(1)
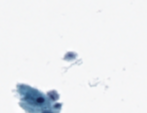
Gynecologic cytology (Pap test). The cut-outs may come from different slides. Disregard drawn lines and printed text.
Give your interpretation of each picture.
The finding here is Trichomonas vaginalis.
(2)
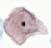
Seen here: superficial squamous cell(s) (category: normal cellular component).
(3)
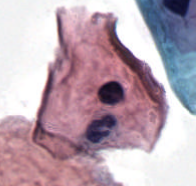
The finding here is superficial squamous cell(s).
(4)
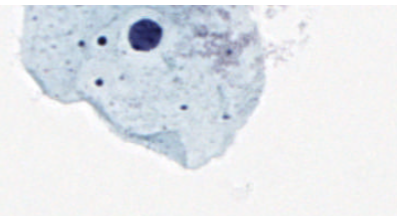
The finding here is intermediate squamous cell(s).
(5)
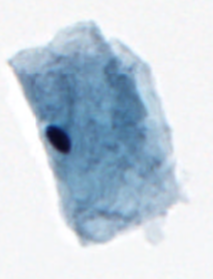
Interpretation: superficial squamous cell(s).